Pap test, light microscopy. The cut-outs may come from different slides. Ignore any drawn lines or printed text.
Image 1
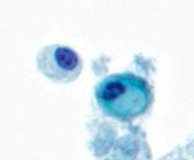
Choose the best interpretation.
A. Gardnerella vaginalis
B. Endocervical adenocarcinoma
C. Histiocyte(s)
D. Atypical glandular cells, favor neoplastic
C. Histiocyte(s)
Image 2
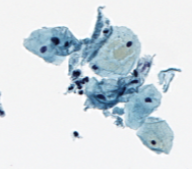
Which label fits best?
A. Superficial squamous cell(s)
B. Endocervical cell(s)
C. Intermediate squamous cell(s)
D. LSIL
C. Intermediate squamous cell(s)
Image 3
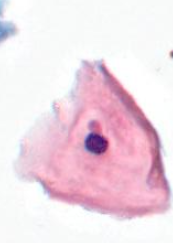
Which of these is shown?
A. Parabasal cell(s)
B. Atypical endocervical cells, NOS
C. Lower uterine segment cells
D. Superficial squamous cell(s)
D. Superficial squamous cell(s)